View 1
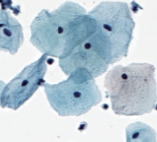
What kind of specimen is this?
Cervical Pap test under the microscope.
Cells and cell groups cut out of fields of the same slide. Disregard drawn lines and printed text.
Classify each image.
Read as intermediate squamous cell(s).
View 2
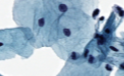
Intermediate squamous cell(s). Category: normal cellular component.
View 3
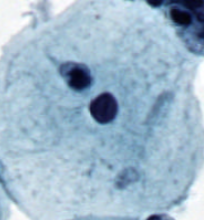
The finding here is intermediate squamous cell(s).
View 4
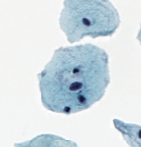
Intermediate squamous cell(s).